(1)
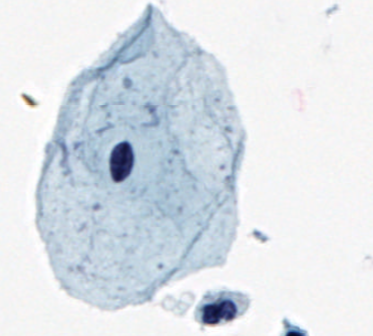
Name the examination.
Pap test, light microscopy.
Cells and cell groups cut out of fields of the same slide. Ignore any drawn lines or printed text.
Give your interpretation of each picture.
This shows intermediate squamous cell(s).
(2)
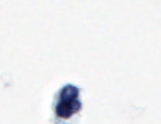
The finding here is neutrophil(s).
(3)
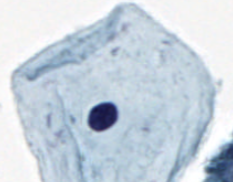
Superficial squamous cell(s).
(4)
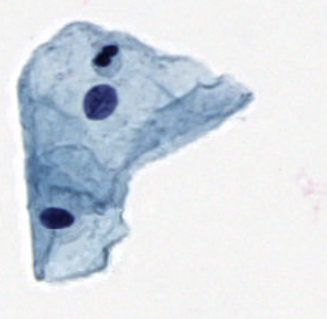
Interpretation: intermediate squamous cell(s).